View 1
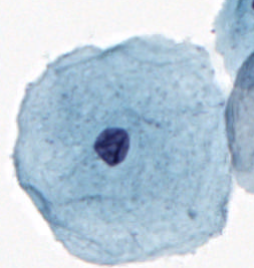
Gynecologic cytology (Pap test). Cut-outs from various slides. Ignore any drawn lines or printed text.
Intermediate squamous cell(s).
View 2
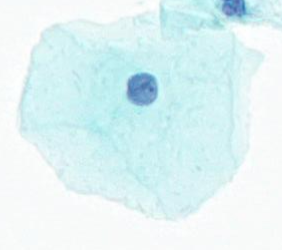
Intermediate squamous cell(s).
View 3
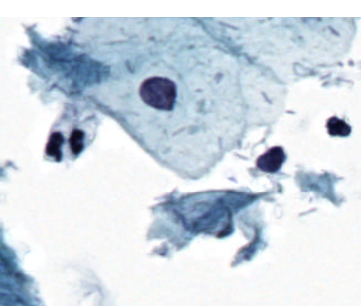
Interpretation: intermediate squamous cell(s).
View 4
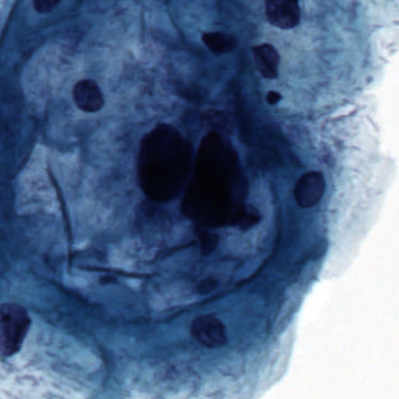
LSIL. Category: epithelial cell abnormality, squamous.